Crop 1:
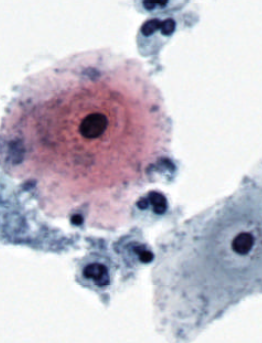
Cervical Pap test under the microscope.
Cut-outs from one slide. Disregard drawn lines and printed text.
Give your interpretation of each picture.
The finding here is Gardnerella vaginalis.
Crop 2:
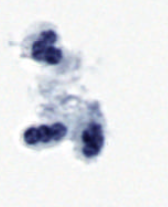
Neutrophil(s).
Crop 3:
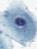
Seen here: intermediate squamous cell(s) (category: normal cellular component).
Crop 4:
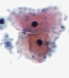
Interpretation: Gardnerella vaginalis.
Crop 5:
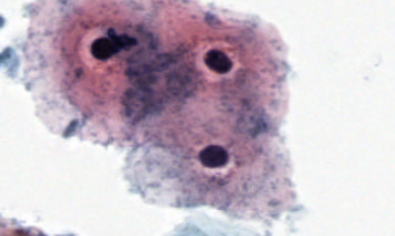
Interpretation: Gardnerella vaginalis.